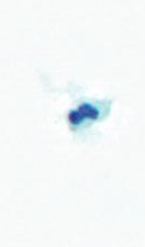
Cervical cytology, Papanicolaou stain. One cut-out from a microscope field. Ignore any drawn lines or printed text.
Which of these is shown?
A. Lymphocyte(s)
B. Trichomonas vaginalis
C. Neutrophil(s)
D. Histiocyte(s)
C. Neutrophil(s)